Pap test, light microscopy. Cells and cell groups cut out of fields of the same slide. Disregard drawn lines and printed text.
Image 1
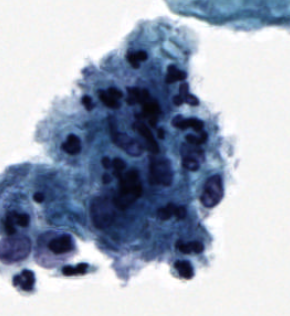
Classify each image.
Read as neutrophil(s).
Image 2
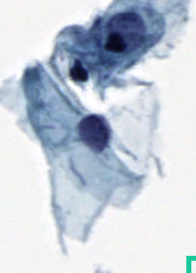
Intermediate squamous cell(s). Category: normal cellular component.
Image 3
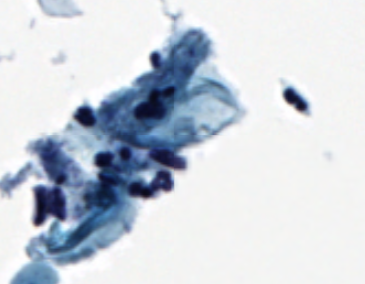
Read as neutrophil(s).
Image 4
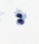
Read as neutrophil(s).